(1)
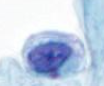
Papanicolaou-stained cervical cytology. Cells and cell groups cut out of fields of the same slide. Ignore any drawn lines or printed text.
Finding: HSIL
Category: epithelial cell abnormality, squamous
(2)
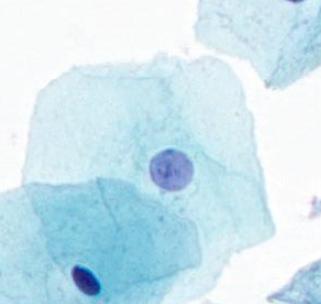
Finding: intermediate squamous cell(s)
Category: normal cellular component
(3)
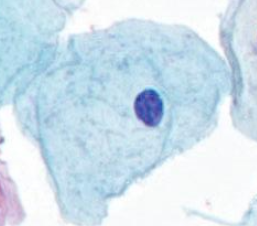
Finding: intermediate squamous cell(s)
Category: normal cellular component
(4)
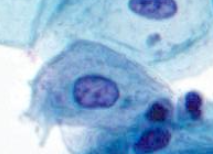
Finding: low-grade squamous intraepithelial lesion (LSIL)
Category: epithelial cell abnormality, squamous
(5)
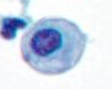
Finding: parabasal cell(s)
Category: normal cellular component
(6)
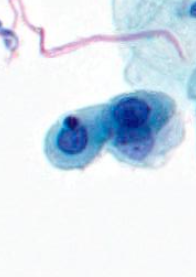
Finding: squamous metaplasia
Category: non-neoplastic finding
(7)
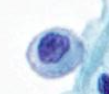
Finding: HSIL
Category: epithelial cell abnormality, squamous
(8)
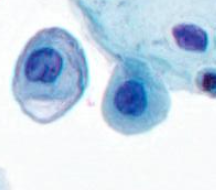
Finding: atypical squamous cells of undetermined significance (ASC-US)
Category: epithelial cell abnormality, squamous